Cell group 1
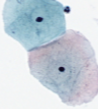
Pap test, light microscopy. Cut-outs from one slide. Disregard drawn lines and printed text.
Seen here: superficial squamous cell(s) (category: normal cellular component).
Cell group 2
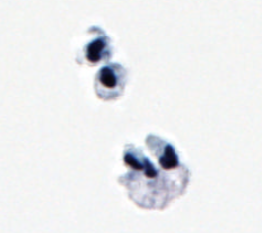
Read as neutrophil(s).
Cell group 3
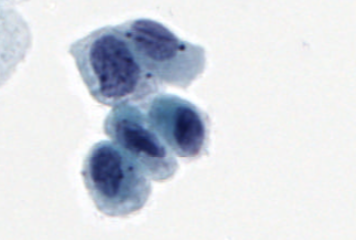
The finding here is atypical squamous cells, cannot exclude HSIL (ASC-H).
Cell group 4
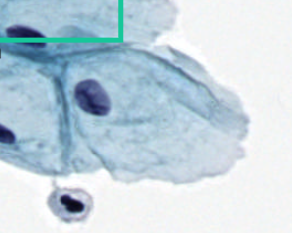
The finding here is intermediate squamous cell(s).
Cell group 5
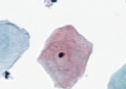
Superficial squamous cell(s). Category: normal cellular component.